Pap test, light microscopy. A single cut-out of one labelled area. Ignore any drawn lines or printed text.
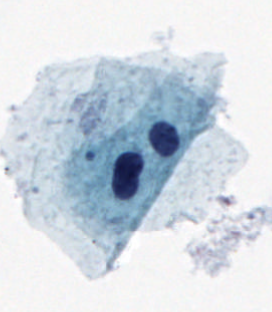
Intermediate squamous cell(s).